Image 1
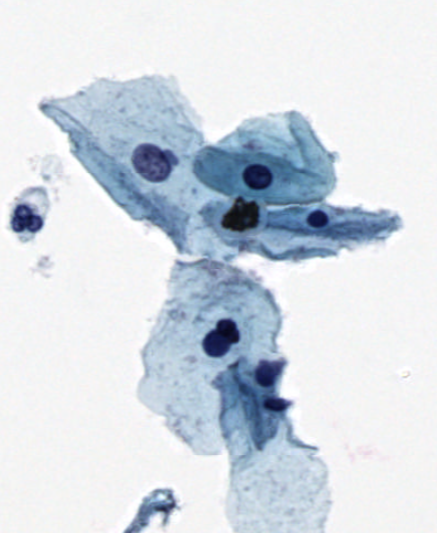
Pap test, light microscopy.
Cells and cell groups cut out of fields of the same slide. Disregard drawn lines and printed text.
{"finding": "intermediate squamous cell(s)", "category": "normal cellular component"}
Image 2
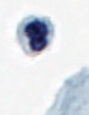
{"finding": "neutrophil(s)"}